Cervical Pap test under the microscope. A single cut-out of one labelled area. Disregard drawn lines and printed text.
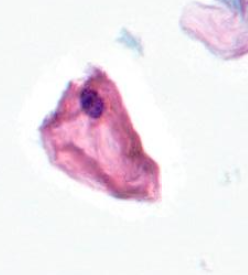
Interpretation: superficial squamous cell(s).